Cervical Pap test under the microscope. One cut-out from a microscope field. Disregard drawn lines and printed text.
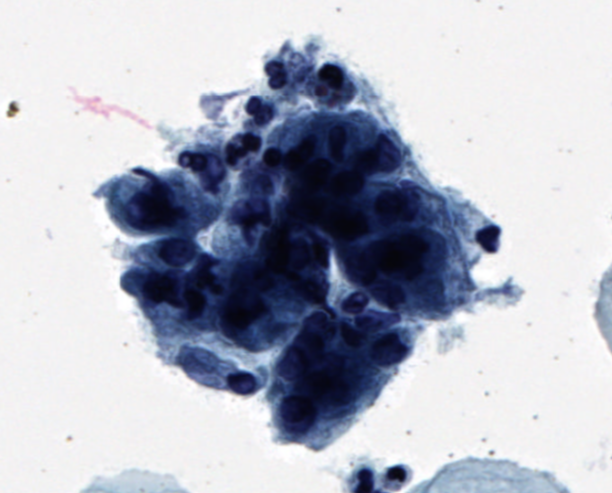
Finding: endocervical cell(s)
Category: normal cellular component